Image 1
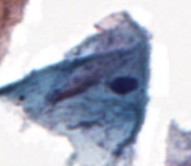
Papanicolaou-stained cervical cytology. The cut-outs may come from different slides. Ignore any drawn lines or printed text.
Read as superficial squamous cell(s).
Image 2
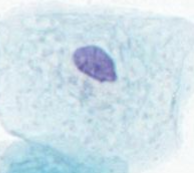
Read as intermediate squamous cell(s).